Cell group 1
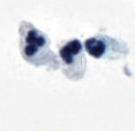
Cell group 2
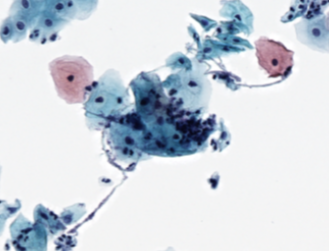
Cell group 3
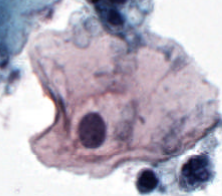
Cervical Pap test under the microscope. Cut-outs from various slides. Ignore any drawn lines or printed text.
Cell group 1: neutrophil(s)
Cell group 2: fungal organisms morphologically consistent with Candida spp.
Cell group 3: superficial squamous cell(s)